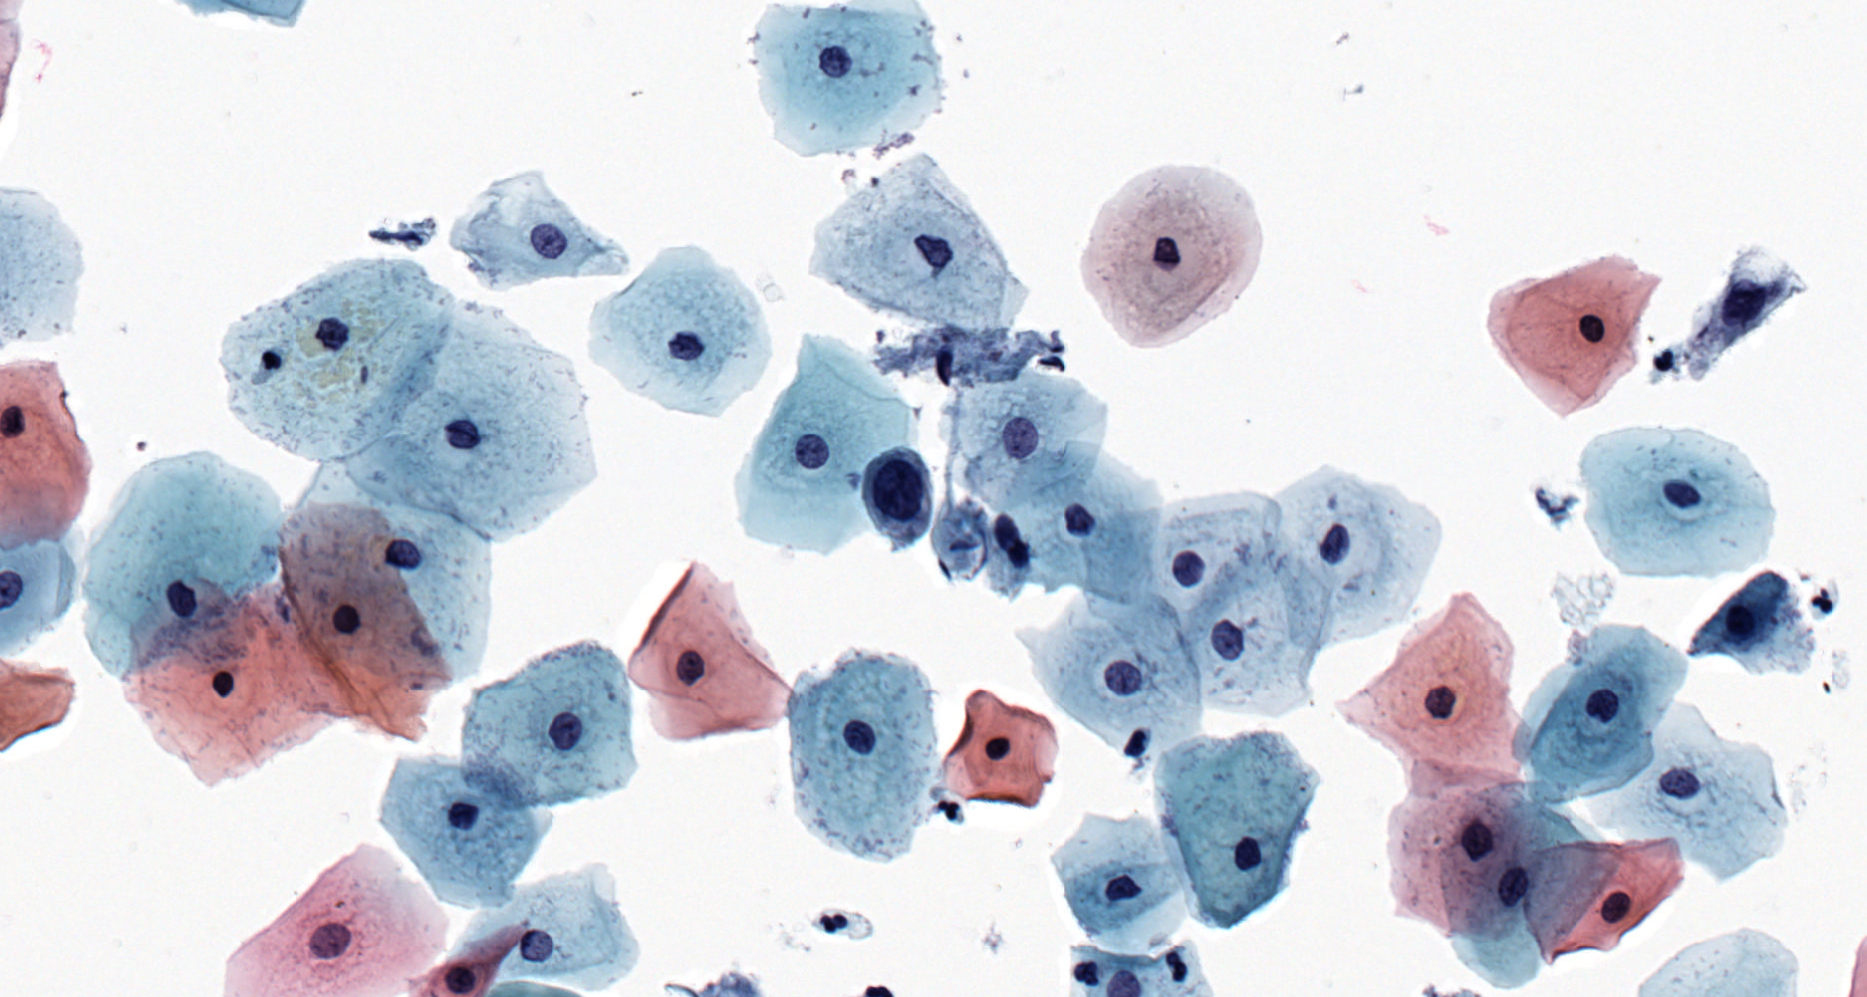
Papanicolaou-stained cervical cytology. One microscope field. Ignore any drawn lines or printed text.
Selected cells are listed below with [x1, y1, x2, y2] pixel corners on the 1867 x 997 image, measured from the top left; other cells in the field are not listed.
- [203, 207, 469, 483]: superficial squamous cell(s)
- [235, 490, 454, 766]: superficial squamous cell(s)
- [838, 424, 973, 572]: HSIL
- [851, 434, 958, 562]: HSIL
- [926, 665, 1090, 832]: superficial squamous cell(s)
- [1065, 113, 1283, 363]: superficial squamous cell(s)
- [1457, 226, 1679, 437]: superficial squamous cell(s)